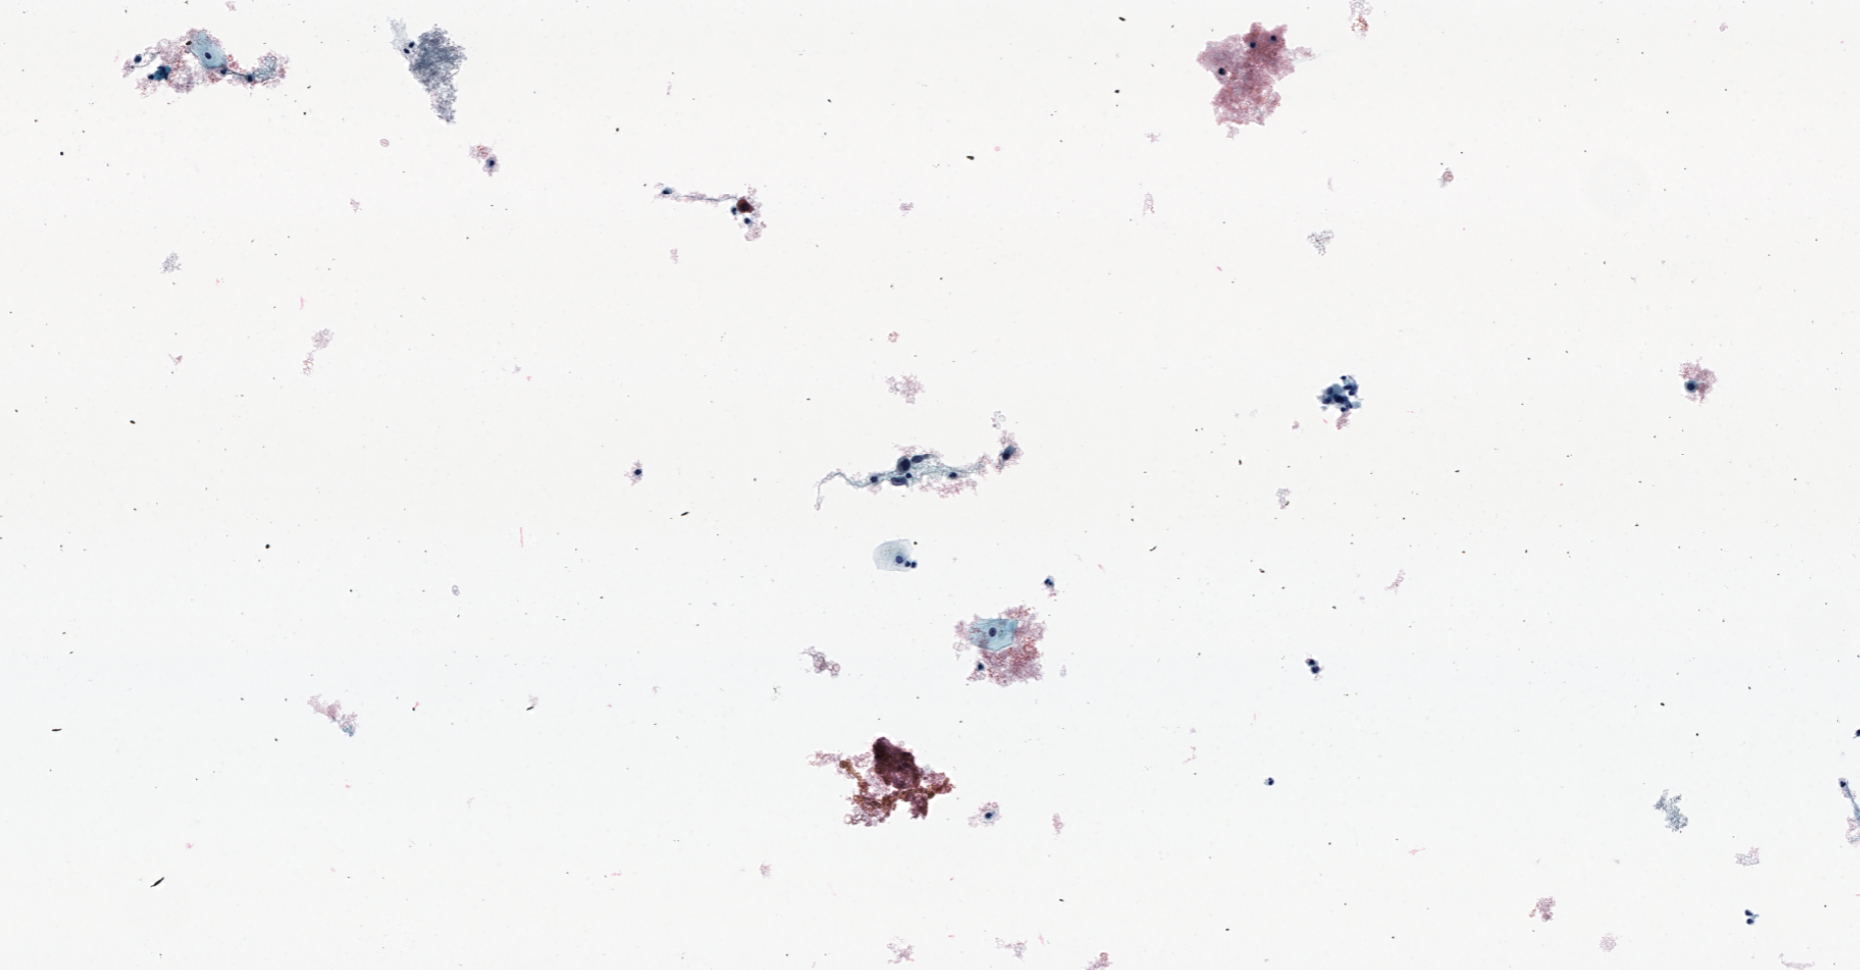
Cervical Pap test under the microscope.
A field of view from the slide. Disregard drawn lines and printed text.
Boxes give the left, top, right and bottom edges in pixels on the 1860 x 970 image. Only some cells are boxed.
High-grade squamous intraepithelial lesion (HSIL) at left=821, top=391, right=971, bottom=540